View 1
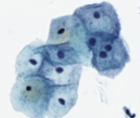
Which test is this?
Cervical cytology, Papanicolaou stain.
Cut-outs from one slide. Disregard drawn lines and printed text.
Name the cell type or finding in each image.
This shows intermediate squamous cell(s).
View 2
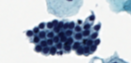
Read as endocervical cell(s).
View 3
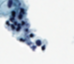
Interpretation: neutrophil(s).
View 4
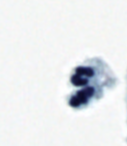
The finding here is neutrophil(s).